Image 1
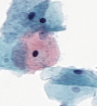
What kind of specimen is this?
Papanicolaou-stained cervical cytology.
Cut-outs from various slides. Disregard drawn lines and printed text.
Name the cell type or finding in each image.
Superficial squamous cell(s). Category: normal cellular component.
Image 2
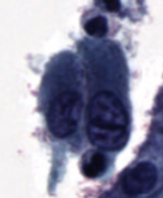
This shows squamous metaplasia.
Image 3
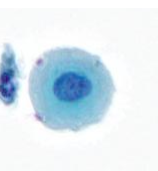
Squamous metaplasia. Category: non-neoplastic finding.
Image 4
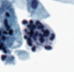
The finding here is polymorphonuclear neutrophil(s).
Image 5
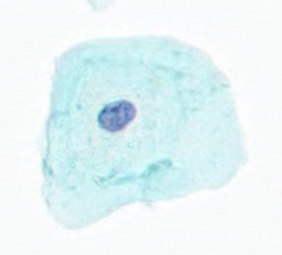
Intermediate squamous cell(s).
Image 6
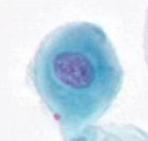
Squamous metaplasia.